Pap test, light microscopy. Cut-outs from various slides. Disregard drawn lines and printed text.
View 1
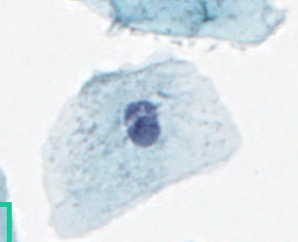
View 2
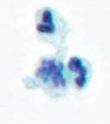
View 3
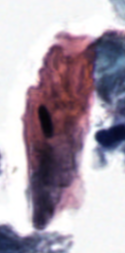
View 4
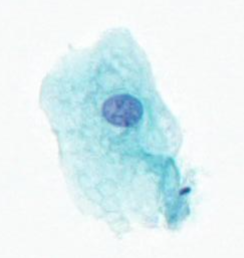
View 1: intermediate squamous cell(s)
View 2: polymorphonuclear neutrophil(s)
View 3: superficial squamous cell(s)
View 4: intermediate squamous cell(s)